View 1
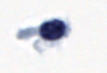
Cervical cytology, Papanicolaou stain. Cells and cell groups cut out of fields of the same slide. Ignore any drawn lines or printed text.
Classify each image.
Lymphocyte(s).
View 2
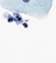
Polymorphonuclear neutrophil(s).
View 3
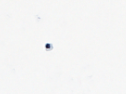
Polymorphonuclear neutrophil(s).
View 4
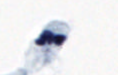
Polymorphonuclear neutrophil(s).
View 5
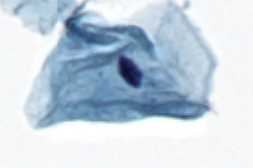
Intermediate squamous cell(s). Category: normal cellular component.